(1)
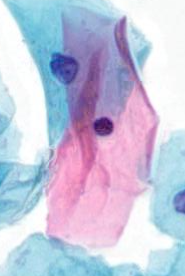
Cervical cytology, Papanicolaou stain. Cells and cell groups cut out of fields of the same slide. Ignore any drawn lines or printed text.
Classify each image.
Seen here: superficial squamous cell(s) (category: normal cellular component).
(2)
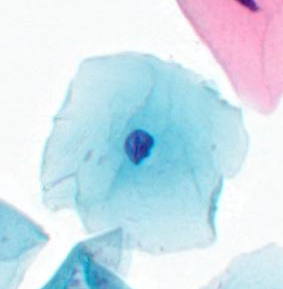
Seen here: intermediate squamous cell(s) (category: normal cellular component).
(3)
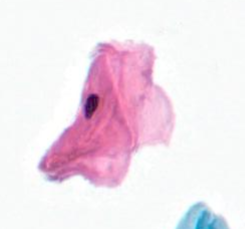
Read as superficial squamous cell(s).
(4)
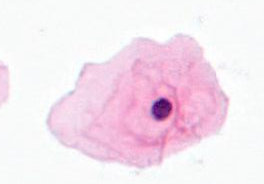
Superficial squamous cell(s). Category: normal cellular component.
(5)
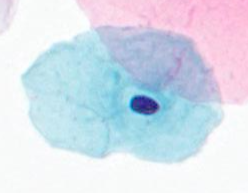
Interpretation: superficial squamous cell(s).